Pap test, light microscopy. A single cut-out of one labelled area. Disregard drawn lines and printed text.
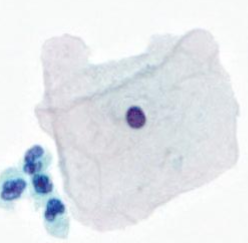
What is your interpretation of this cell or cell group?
The finding here is superficial squamous cell(s).